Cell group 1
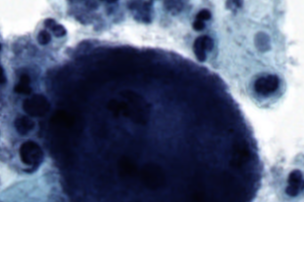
Pap test, light microscopy.
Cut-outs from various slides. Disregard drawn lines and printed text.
This shows Gardnerella vaginalis (shift in flora suggestive of bacterial vaginosis).
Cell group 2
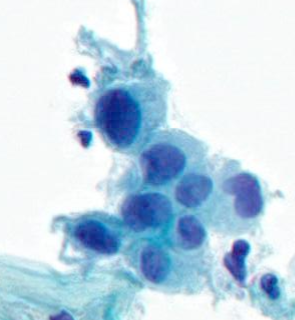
Atypical glandular cells, favor neoplastic. Category: epithelial cell abnormality, glandular.
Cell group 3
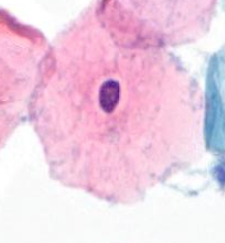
Read as squamous cell(s) with a perinuclear halo.